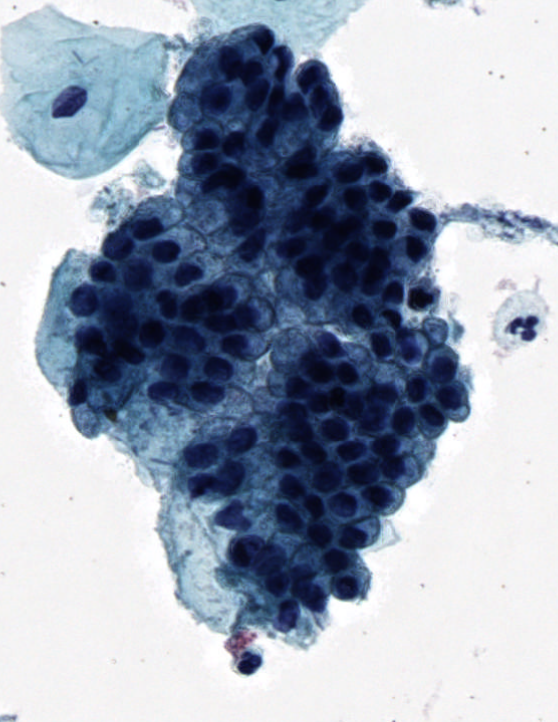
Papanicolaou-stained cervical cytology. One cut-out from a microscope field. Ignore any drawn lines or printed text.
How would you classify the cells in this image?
Seen here: endocervical cell(s) (category: normal cellular component).